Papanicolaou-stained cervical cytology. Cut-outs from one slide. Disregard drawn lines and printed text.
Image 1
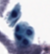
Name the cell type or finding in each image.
Squamous metaplasia.
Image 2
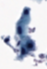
Read as squamous metaplasia.
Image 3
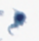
Squamous metaplasia. Category: non-neoplastic finding.
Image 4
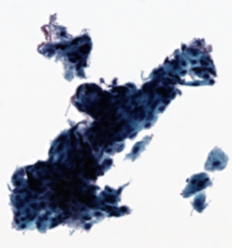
Squamous metaplasia. Category: non-neoplastic finding.
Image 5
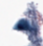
Squamous metaplasia.